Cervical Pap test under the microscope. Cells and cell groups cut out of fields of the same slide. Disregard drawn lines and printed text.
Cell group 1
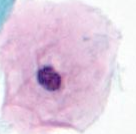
This shows superficial squamous cell(s).
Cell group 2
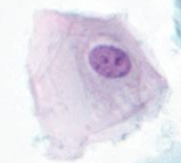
This shows keratotic change.
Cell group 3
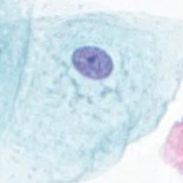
Read as intermediate squamous cell(s).
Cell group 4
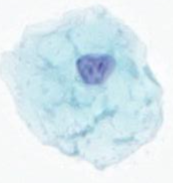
Intermediate squamous cell(s). Category: normal cellular component.
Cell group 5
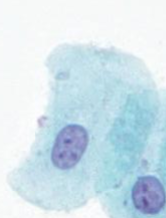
This shows intermediate squamous cell(s).
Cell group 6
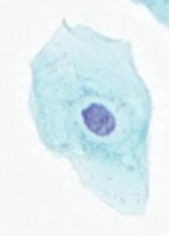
Squamous cell(s) with a perinuclear halo.